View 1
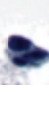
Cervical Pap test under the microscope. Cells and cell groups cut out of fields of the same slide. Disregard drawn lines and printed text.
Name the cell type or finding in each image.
Read as polymorphonuclear neutrophil(s).
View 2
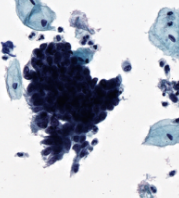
This shows atypical glandular cells, favor neoplastic.
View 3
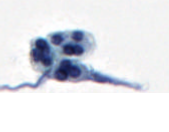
This shows polymorphonuclear neutrophil(s).